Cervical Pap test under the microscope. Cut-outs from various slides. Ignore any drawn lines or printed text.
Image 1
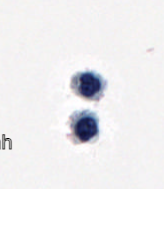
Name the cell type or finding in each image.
This shows neutrophil(s).
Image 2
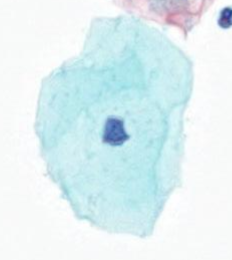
This shows superficial squamous cell(s).
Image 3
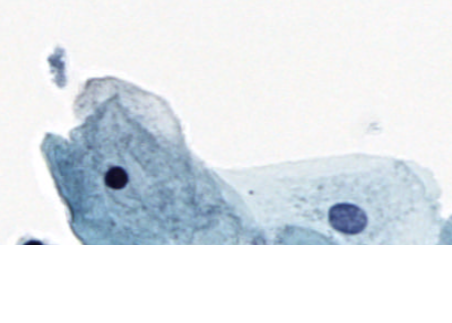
This shows superficial squamous cell(s).
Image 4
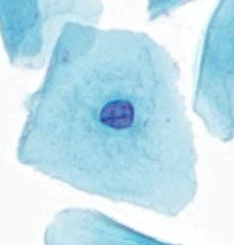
Interpretation: intermediate squamous cell(s).
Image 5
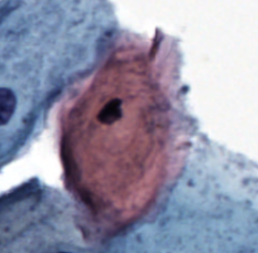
Seen here: superficial squamous cell(s) (category: normal cellular component).